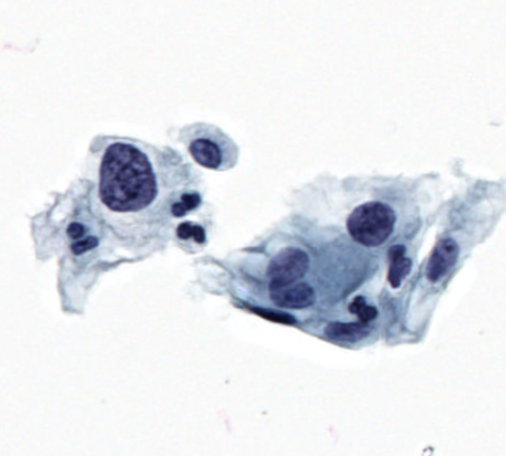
Cervical Pap test under the microscope.
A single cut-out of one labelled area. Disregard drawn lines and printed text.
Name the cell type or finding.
This shows HSIL.